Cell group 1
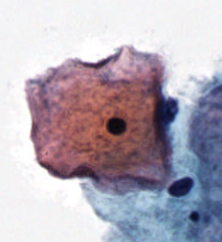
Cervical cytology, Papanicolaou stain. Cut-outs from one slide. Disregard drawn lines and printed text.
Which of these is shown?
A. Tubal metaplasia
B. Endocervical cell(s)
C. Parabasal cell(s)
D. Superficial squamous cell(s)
D. Superficial squamous cell(s)
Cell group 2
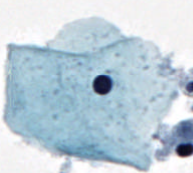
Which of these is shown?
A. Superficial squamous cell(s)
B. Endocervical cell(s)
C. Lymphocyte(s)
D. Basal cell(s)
A. Superficial squamous cell(s)